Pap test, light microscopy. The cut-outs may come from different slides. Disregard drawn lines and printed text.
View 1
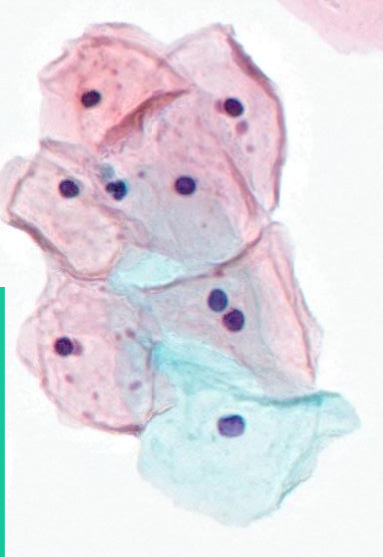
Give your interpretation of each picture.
Superficial squamous cell(s).
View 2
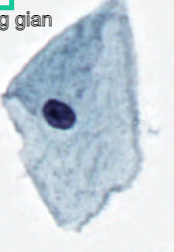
Read as intermediate squamous cell(s).
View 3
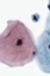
The finding here is superficial squamous cell(s).
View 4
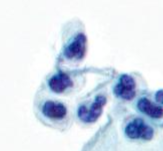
This shows neutrophil(s).
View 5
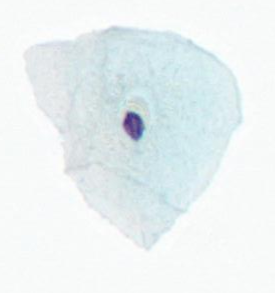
Seen here: intermediate squamous cell(s) (category: normal cellular component).
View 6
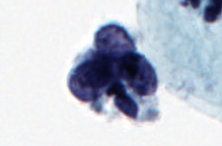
High-grade squamous intraepithelial lesion (HSIL).
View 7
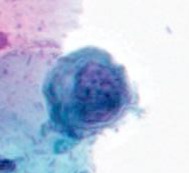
Cell(s) infected with herpes simplex virus (HSV). Category: organism.
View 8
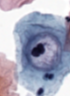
Interpretation: LSIL.